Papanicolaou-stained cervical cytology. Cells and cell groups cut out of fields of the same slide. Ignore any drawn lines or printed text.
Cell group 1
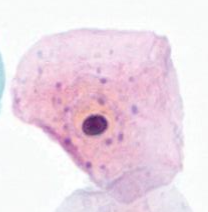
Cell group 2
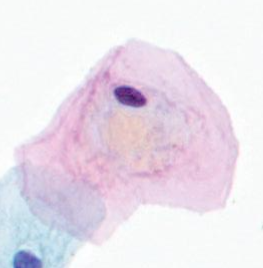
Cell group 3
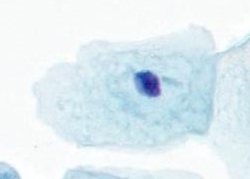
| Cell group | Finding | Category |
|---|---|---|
| 1 | superficial squamous cell(s) | normal cellular component |
| 2 | superficial squamous cell(s) | normal cellular component |
| 3 | intermediate squamous cell(s) | normal cellular component |